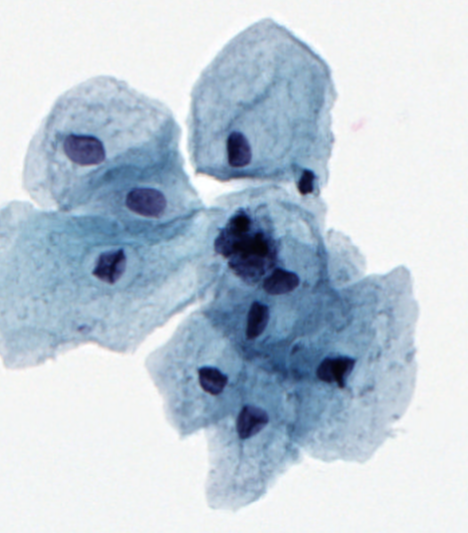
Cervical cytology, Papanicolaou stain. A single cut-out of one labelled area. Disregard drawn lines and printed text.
Intermediate squamous cell(s).